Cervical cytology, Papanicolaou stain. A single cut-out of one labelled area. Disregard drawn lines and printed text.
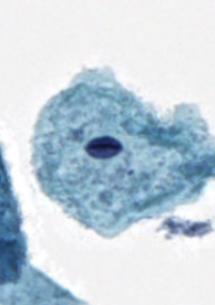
This shows intermediate squamous cell(s).